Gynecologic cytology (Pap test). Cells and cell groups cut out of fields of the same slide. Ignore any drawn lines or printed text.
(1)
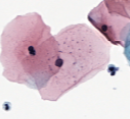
Read as superficial squamous cell(s).
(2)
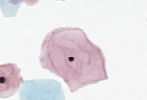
This shows superficial squamous cell(s).
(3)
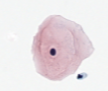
This shows superficial squamous cell(s).
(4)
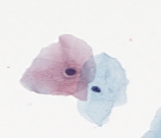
Interpretation: superficial squamous cell(s).